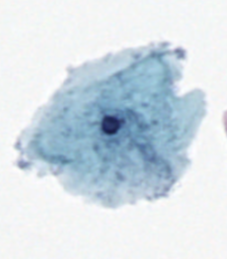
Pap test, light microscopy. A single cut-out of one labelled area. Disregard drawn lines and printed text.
Interpretation: superficial squamous cell(s).